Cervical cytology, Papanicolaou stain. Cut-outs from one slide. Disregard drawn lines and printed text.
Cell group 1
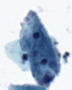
The finding here is shift in flora suggestive of bacterial vaginosis.
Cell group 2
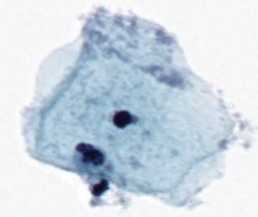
Read as intermediate squamous cell(s).
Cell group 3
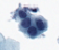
This shows HSIL.
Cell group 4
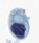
Interpretation: ASC-H.
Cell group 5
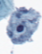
The finding here is shift in flora suggestive of bacterial vaginosis.
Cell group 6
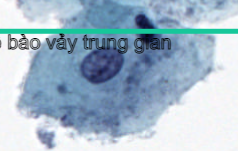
The finding here is atypical squamous cells of undetermined significance (ASC-US).
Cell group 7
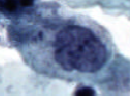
Interpretation: HSIL.
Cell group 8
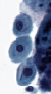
The finding here is parabasal cell(s).